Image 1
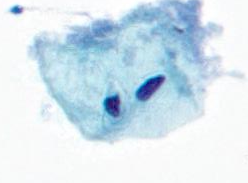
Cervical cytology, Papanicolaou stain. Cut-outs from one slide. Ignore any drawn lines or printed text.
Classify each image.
Superficial squamous cell(s).
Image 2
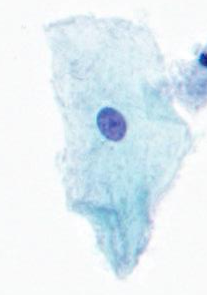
The finding here is intermediate squamous cell(s).
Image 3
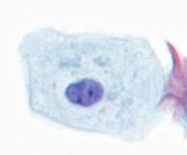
Interpretation: intermediate squamous cell(s).
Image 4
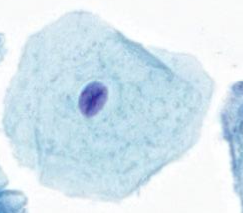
The finding here is intermediate squamous cell(s).